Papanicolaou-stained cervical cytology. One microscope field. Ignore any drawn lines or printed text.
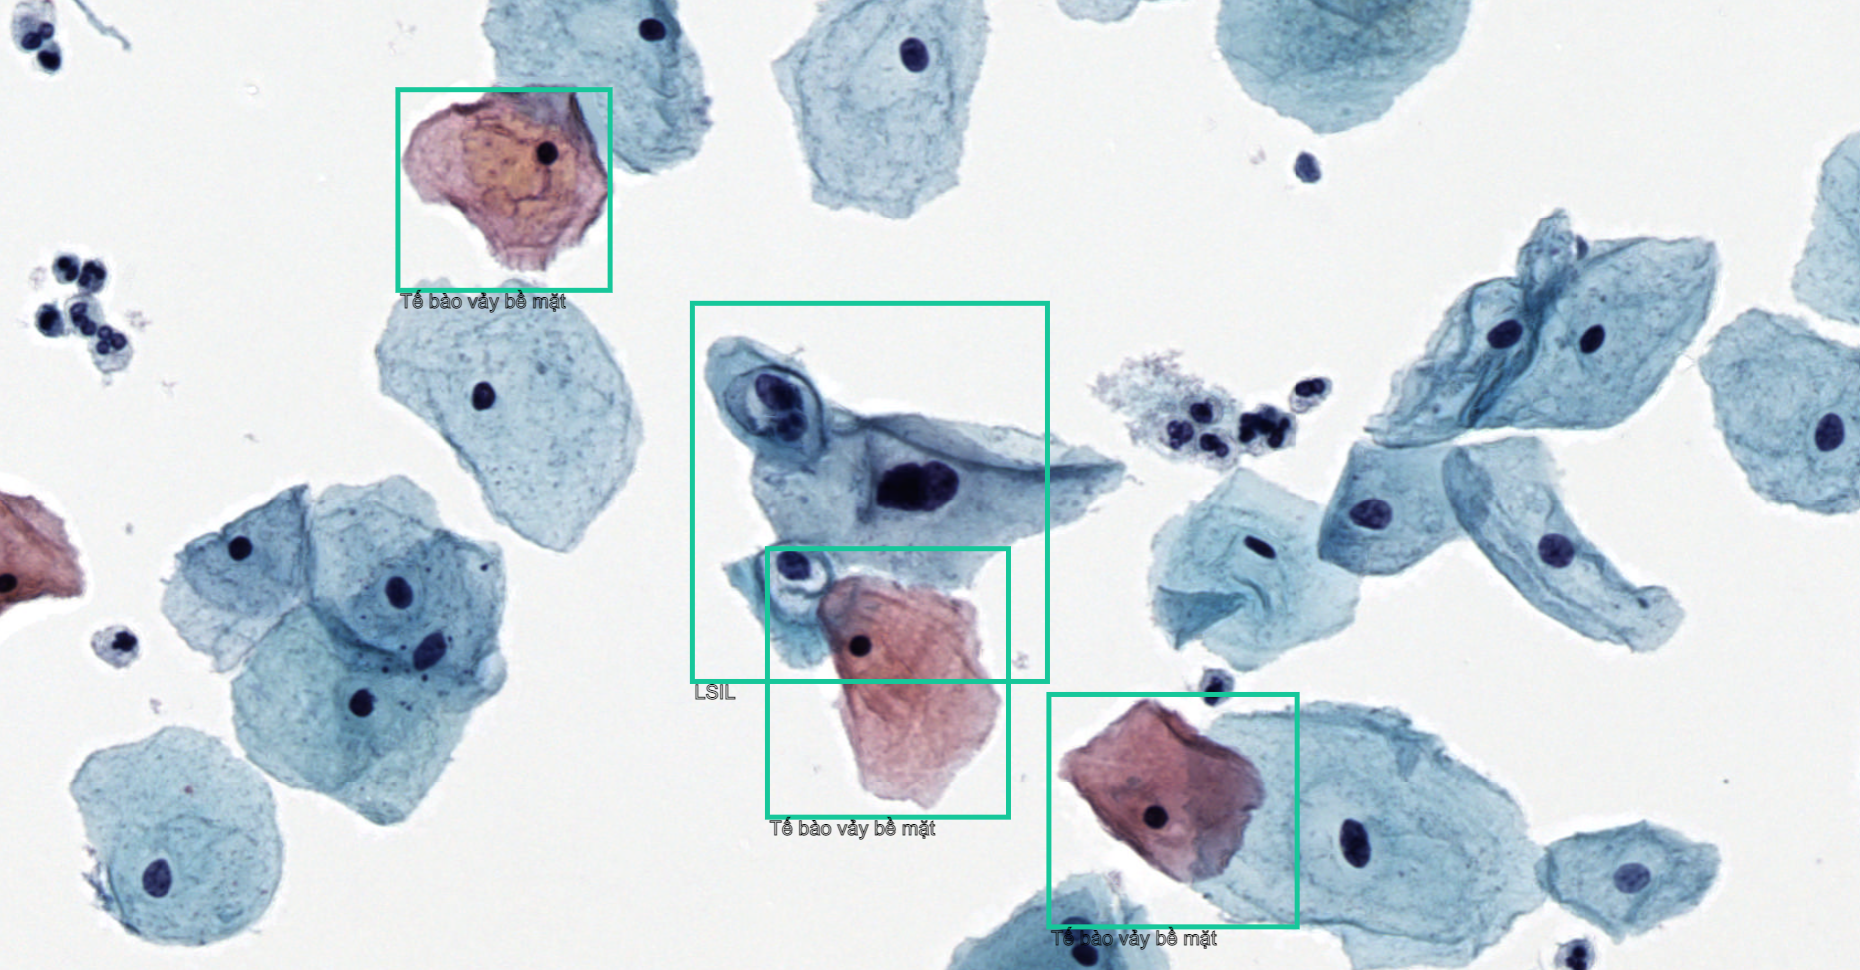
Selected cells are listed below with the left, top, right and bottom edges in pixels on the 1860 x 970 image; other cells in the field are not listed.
1. Intermediate squamous cell(s): left=53, top=718, right=369, bottom=970
2. Intermediate squamous cell(s): left=158, top=487, right=544, bottom=847
3. Intermediate squamous cell(s): left=365, top=273, right=656, bottom=567
4. Superficial squamous cell(s): left=398, top=90, right=610, bottom=290
5. Low-grade squamous intraepithelial lesion (LSIL): left=692, top=303, right=1047, bottom=681
6. Superficial squamous cell(s): left=767, top=549, right=1008, bottom=817
7. Intermediate squamous cell(s): left=793, top=6, right=1017, bottom=260
8. Superficial squamous cell(s): left=1049, top=694, right=1297, bottom=927
9. Intermediate squamous cell(s): left=1124, top=440, right=1375, bottom=689
10. Intermediate squamous cell(s): left=1176, top=676, right=1593, bottom=959
11. Intermediate squamous cell(s): left=1317, top=201, right=1727, bottom=684